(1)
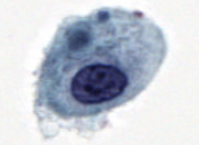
Papanicolaou-stained cervical cytology.
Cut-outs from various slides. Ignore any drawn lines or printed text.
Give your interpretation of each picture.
The finding here is intermediate squamous cell(s).
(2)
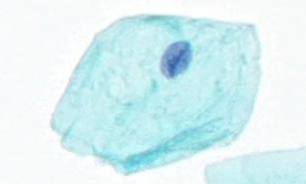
The finding here is intermediate squamous cell(s).
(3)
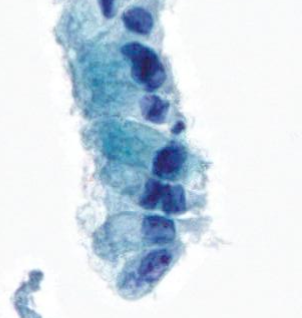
Endocervical cell(s).
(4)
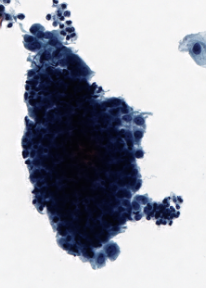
Interpretation: endometrial cells.